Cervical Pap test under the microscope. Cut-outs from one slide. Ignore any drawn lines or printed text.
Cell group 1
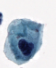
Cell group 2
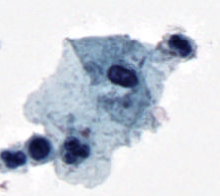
Cell group 1: atypical squamous cells of undetermined significance (ASC-US)
Cell group 2: intermediate squamous cell(s)